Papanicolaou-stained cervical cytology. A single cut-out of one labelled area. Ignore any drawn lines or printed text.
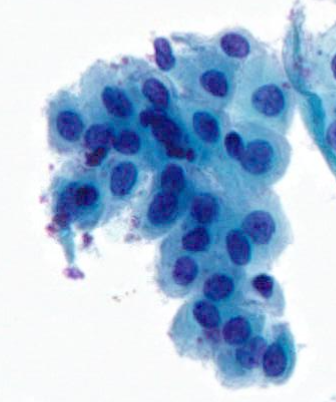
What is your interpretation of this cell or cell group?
This shows parabasal cell(s).